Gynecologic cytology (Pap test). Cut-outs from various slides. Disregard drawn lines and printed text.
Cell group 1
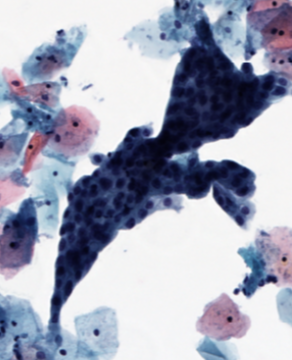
{"finding": "endocervical cell(s)", "category": "normal cellular component"}
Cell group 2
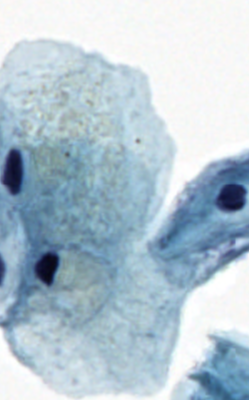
{"finding": "superficial squamous cell(s)", "category": "normal cellular component"}